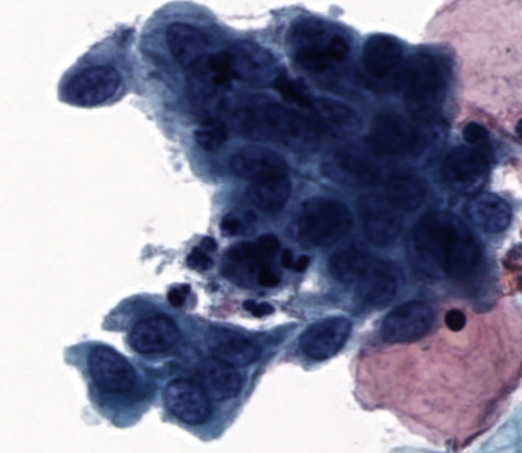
Papanicolaou-stained cervical cytology.
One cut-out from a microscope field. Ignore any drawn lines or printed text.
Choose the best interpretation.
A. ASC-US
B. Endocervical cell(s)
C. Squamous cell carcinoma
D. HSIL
D. HSIL